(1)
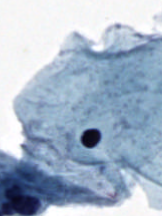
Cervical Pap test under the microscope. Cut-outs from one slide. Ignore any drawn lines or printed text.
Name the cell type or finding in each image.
Superficial squamous cell(s). Category: normal cellular component.
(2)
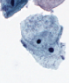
Read as Gardnerella vaginalis.
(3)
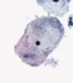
Gardnerella vaginalis. Category: organism.
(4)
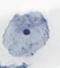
This shows Gardnerella vaginalis.
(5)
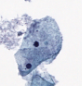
Gardnerella vaginalis. Category: organism.